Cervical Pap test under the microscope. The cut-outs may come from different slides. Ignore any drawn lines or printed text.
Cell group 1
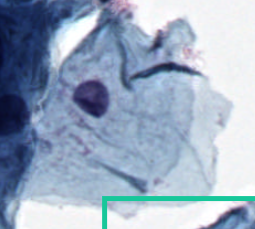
The finding here is intermediate squamous cell(s).
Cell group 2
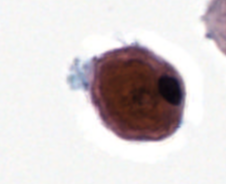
The finding here is keratotic change.
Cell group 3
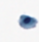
Squamous metaplasia. Category: non-neoplastic finding.
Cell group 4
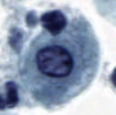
Parabasal cell(s).
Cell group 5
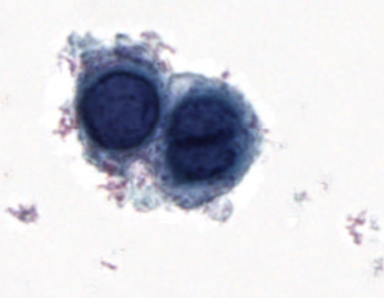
Cell(s) infected with herpes simplex virus (HSV).